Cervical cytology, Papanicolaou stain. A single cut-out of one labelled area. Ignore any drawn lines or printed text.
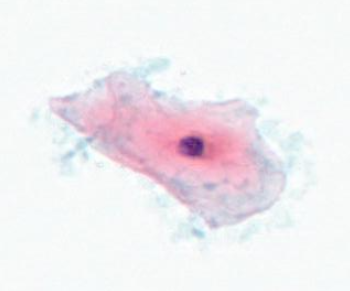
Interpretation: superficial squamous cell(s).